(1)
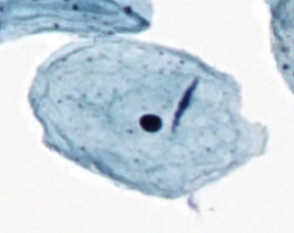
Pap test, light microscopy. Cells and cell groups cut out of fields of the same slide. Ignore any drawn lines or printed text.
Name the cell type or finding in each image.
Seen here: superficial squamous cell(s) (category: normal cellular component).
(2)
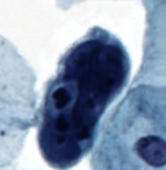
Atypical glandular cells, favor neoplastic.
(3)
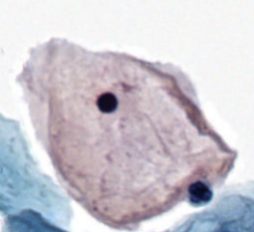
Seen here: superficial squamous cell(s) (category: normal cellular component).
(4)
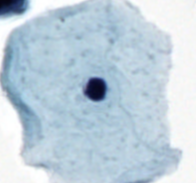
Intermediate squamous cell(s). Category: normal cellular component.
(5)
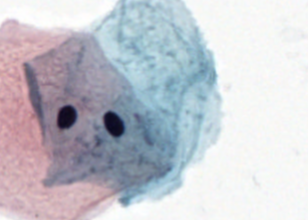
Seen here: superficial squamous cell(s) (category: normal cellular component).
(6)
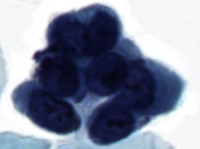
Adenocarcinoma in situ (AIS).
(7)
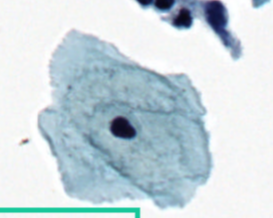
Read as superficial squamous cell(s).
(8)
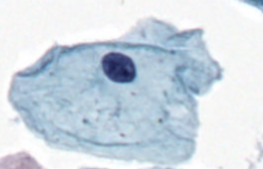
Seen here: intermediate squamous cell(s) (category: normal cellular component).